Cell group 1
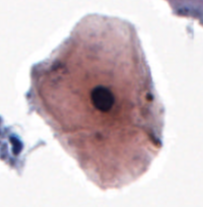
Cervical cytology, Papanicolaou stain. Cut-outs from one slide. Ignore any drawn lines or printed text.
{"finding": "superficial squamous cell(s)", "category": "normal cellular component"}
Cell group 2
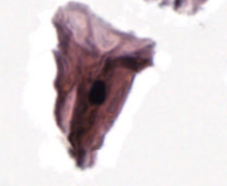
{"finding": "superficial squamous cell(s)", "category": "normal cellular component"}
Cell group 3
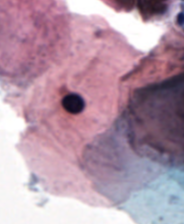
{"finding": "superficial squamous cell(s)", "category": "normal cellular component"}
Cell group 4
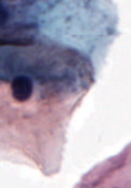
{"finding": "superficial squamous cell(s)", "category": "normal cellular component"}
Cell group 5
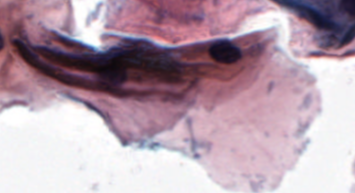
{"finding": "superficial squamous cell(s)", "category": "normal cellular component"}
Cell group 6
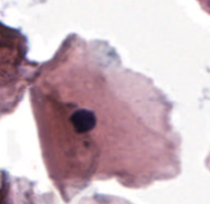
{"finding": "superficial squamous cell(s)", "category": "normal cellular component"}
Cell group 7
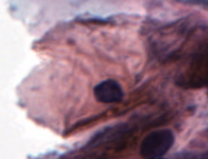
{"finding": "superficial squamous cell(s)", "category": "normal cellular component"}
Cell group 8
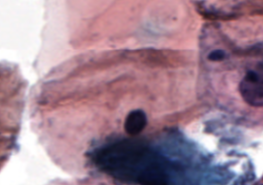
{"finding": "superficial squamous cell(s)", "category": "normal cellular component"}